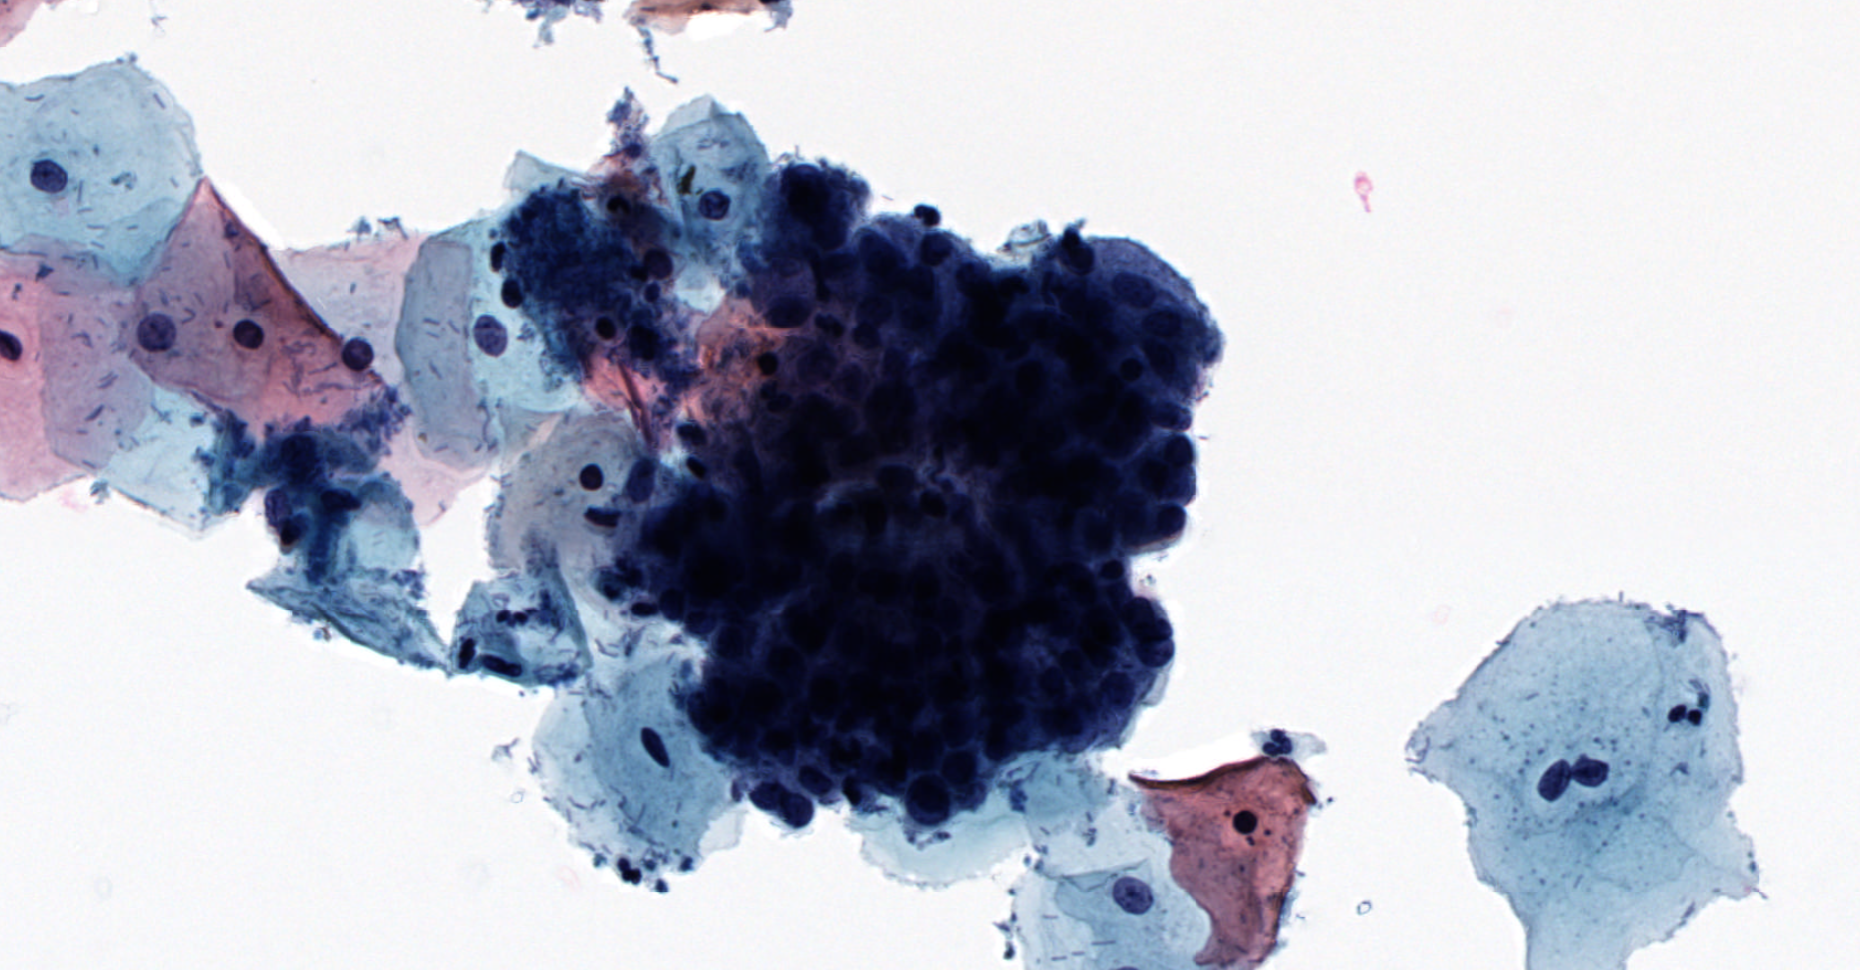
Cervical cytology, Papanicolaou stain.
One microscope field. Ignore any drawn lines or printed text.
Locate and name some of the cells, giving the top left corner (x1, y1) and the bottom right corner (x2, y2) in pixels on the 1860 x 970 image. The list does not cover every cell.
Intermediate squamous cell(s) at x1=2, y1=34, x2=509, y2=740
Endocervical glandular cell(s) at x1=516, y1=102, x2=1333, y2=942
Intermediate squamous cell(s) at x1=1390, y1=558, x2=1831, y2=970